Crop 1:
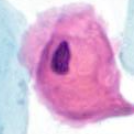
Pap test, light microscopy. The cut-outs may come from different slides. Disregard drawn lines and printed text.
This shows superficial squamous cell(s).
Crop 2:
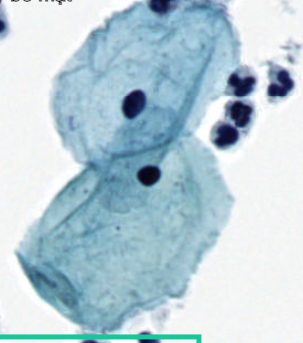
Seen here: superficial squamous cell(s) (category: normal cellular component).
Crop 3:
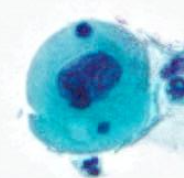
Seen here: atypical squamous cells, cannot exclude HSIL (ASC-H) (category: epithelial cell abnormality, squamous).
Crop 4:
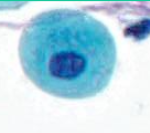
Read as squamous metaplasia.